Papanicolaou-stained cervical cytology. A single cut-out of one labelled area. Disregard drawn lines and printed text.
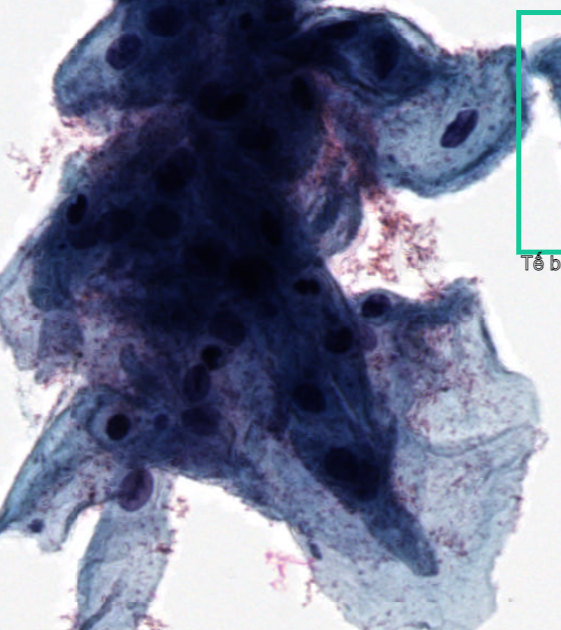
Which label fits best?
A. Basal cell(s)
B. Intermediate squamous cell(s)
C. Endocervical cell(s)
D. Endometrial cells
B. Intermediate squamous cell(s)